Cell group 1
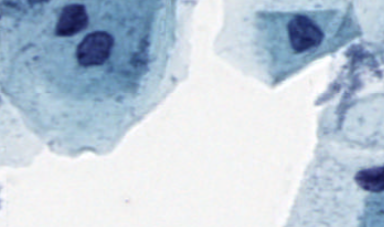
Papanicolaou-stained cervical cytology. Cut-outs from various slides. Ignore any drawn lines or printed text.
Intermediate squamous cell(s). Category: normal cellular component.
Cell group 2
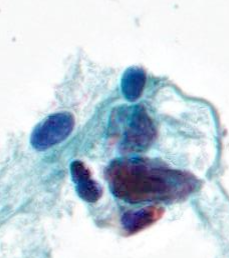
HSIL.
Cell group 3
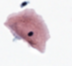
The finding here is superficial squamous cell(s).
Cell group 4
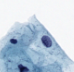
This shows squamous metaplasia.
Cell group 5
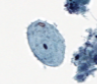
Interpretation: intermediate squamous cell(s).